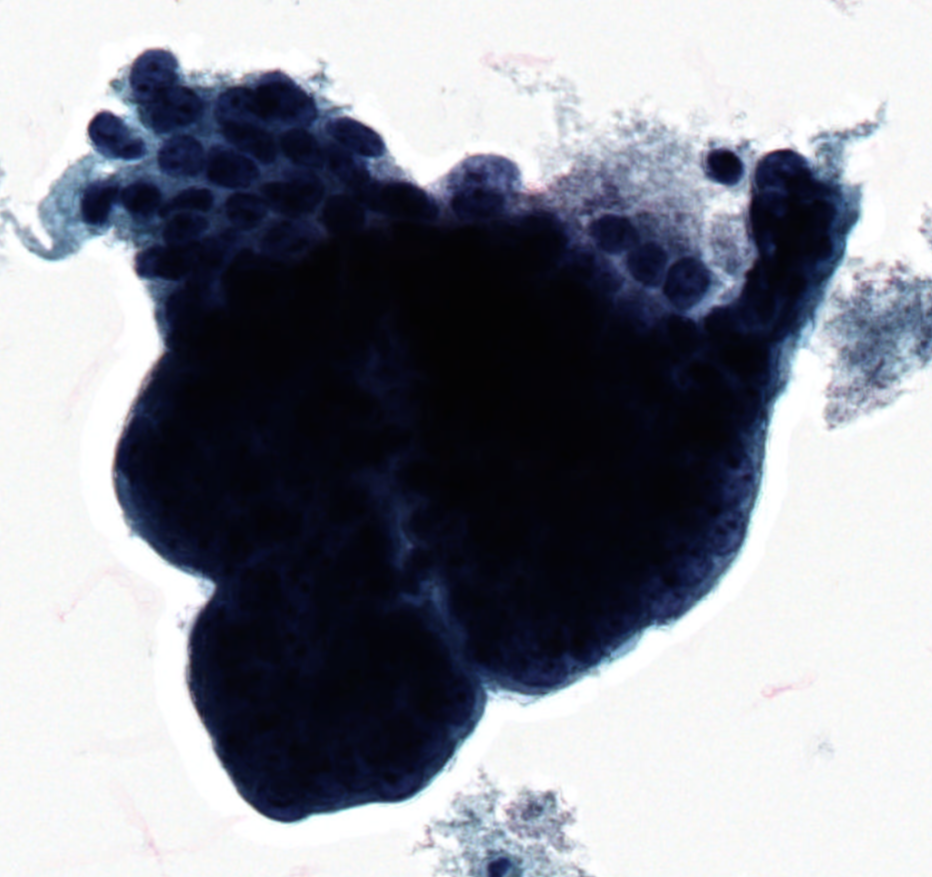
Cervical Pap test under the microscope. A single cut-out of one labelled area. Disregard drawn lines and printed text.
Finding: endometrial cells